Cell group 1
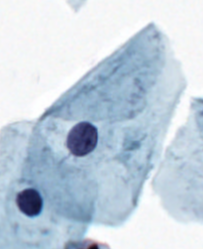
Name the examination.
Gynecologic cytology (Pap test).
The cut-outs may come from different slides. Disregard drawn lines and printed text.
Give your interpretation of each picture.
The finding here is intermediate squamous cell(s).
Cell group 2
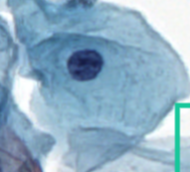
The finding here is intermediate squamous cell(s).
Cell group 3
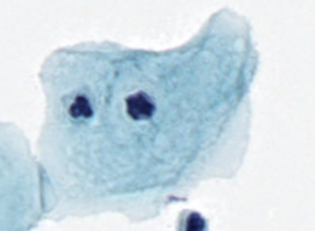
Read as superficial squamous cell(s).
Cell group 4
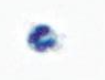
Neutrophil(s).
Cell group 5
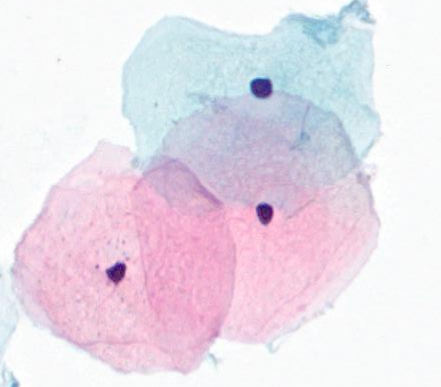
Superficial squamous cell(s).
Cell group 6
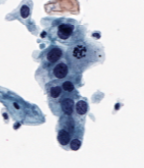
Interpretation: ASC-H.
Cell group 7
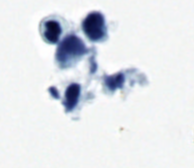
Interpretation: neutrophil(s).
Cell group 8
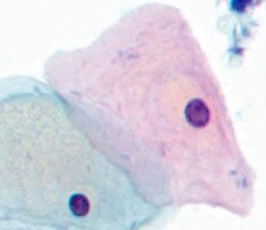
Read as superficial squamous cell(s).